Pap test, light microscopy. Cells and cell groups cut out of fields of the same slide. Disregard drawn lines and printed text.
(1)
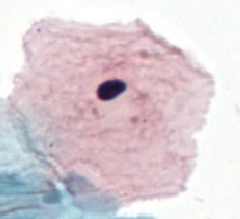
Finding: superficial squamous cell(s)
Category: normal cellular component
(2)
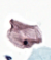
Finding: superficial squamous cell(s)
Category: normal cellular component
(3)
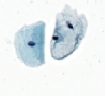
Finding: superficial squamous cell(s)
Category: normal cellular component